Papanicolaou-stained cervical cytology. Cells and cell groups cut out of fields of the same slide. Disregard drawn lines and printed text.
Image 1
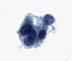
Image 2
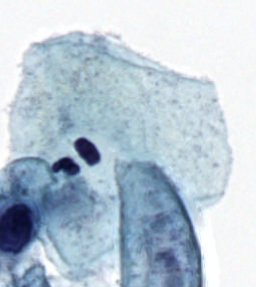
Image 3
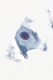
Image 1: LSIL
Image 2: superficial squamous cell(s)
Image 3: parabasal cell(s)